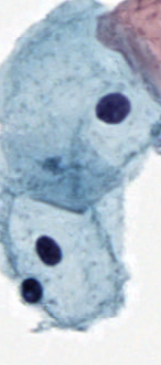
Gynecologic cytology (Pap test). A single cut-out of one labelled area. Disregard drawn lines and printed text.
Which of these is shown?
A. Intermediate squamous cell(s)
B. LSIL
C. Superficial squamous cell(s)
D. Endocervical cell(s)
A. Intermediate squamous cell(s)